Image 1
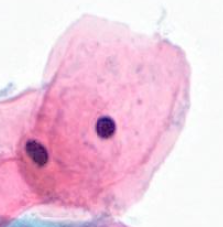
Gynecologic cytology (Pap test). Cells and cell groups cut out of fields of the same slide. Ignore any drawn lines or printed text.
{"finding": "superficial squamous cell(s)", "category": "normal cellular component"}
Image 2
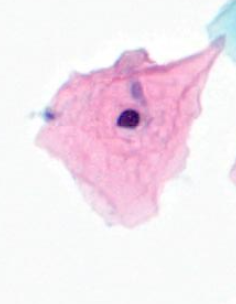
{"finding": "superficial squamous cell(s)", "category": "normal cellular component"}
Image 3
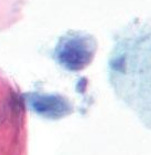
{"finding": "Trichomonas vaginalis", "category": "organism"}
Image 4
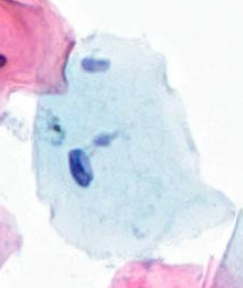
{"finding": "intermediate squamous cell(s)", "category": "normal cellular component"}
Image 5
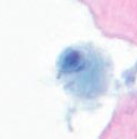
{"finding": "Trichomonas vaginalis", "category": "organism"}